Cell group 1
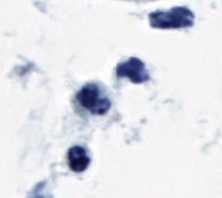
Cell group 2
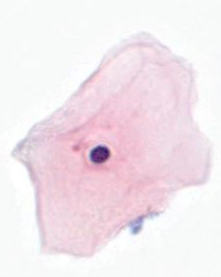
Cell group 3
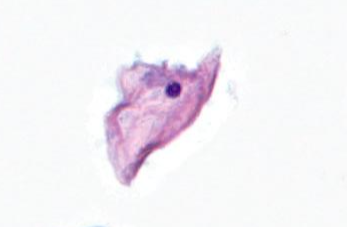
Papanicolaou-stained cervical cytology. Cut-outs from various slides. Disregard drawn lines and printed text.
{"cell_group_1": "neutrophil(s)", "cell_group_2": "superficial squamous cell(s)", "cell_group_3": "superficial squamous cell(s)"}